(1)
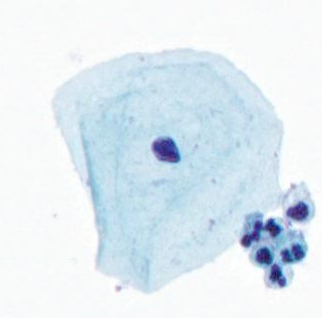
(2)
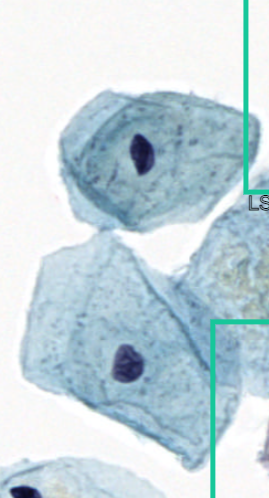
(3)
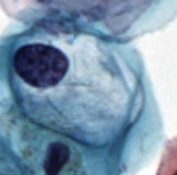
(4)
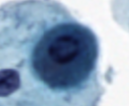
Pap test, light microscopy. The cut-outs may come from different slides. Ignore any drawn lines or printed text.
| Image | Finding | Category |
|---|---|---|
| 1 | intermediate squamous cell(s) | normal cellular component |
| 2 | intermediate squamous cell(s) | normal cellular component |
| 3 | low-grade squamous intraepithelial lesion (LSIL) | epithelial cell abnormality, squamous |
| 4 | basal cell(s) | normal cellular component |